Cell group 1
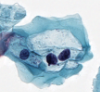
Pap test, light microscopy.
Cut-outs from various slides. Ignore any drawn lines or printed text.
LSIL. Category: epithelial cell abnormality, squamous.
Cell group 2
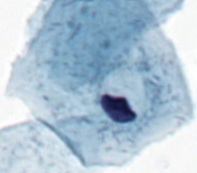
Seen here: superficial squamous cell(s) (category: normal cellular component).